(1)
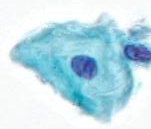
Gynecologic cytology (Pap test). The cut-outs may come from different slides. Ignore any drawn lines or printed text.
Interpretation: LSIL.
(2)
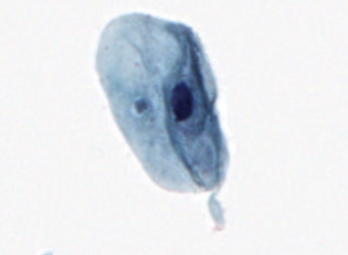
Seen here: intermediate squamous cell(s) (category: normal cellular component).
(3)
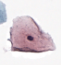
This shows superficial squamous cell(s).
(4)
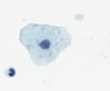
Read as intermediate squamous cell(s).
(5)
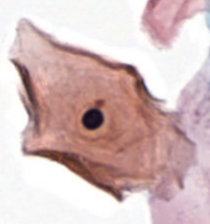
Seen here: superficial squamous cell(s) (category: normal cellular component).
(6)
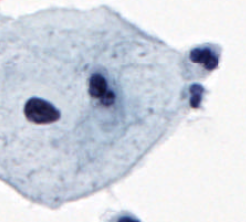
Seen here: intermediate squamous cell(s) (category: normal cellular component).